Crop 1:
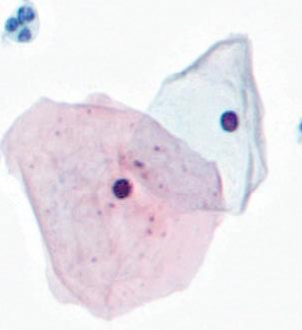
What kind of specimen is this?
Cervical Pap test under the microscope.
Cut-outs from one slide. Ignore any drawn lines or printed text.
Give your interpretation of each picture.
This shows superficial squamous cell(s).
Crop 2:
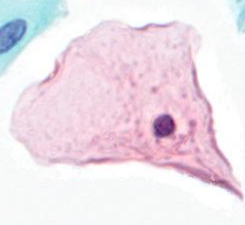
Superficial squamous cell(s).
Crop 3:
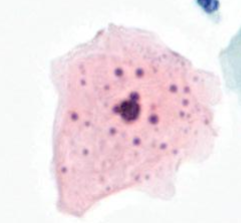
This shows superficial squamous cell(s).
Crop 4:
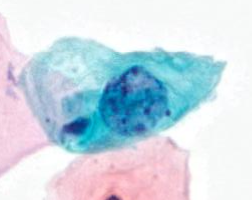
This shows low-grade squamous intraepithelial lesion (LSIL).
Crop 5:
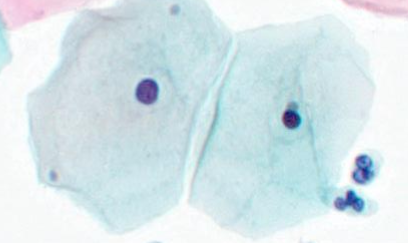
Superficial squamous cell(s).
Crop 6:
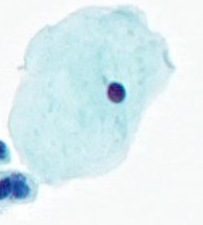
Interpretation: superficial squamous cell(s).